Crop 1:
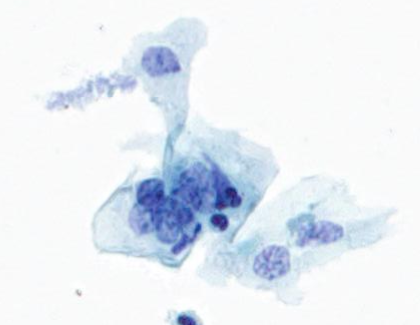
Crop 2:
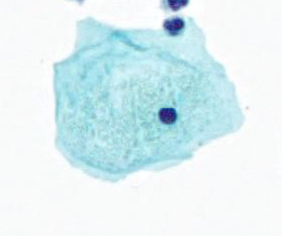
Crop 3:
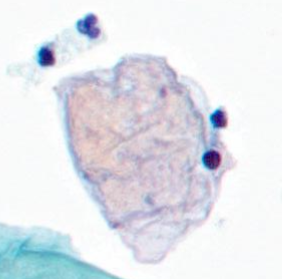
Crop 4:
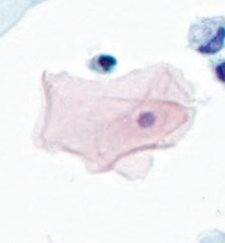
Cervical cytology, Papanicolaou stain.
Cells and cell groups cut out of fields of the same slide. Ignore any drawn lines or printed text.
Crop 1: LSIL
Crop 2: superficial squamous cell(s)
Crop 3: superficial squamous cell(s)
Crop 4: superficial squamous cell(s)